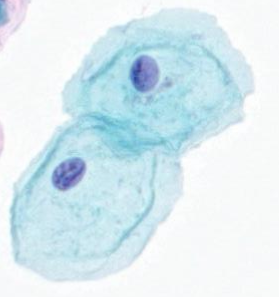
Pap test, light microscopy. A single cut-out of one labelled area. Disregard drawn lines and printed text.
Finding: intermediate squamous cell(s)
Category: normal cellular component